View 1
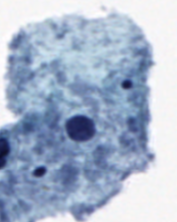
Gynecologic cytology (Pap test).
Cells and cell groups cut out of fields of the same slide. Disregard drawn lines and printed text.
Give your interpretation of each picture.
Shift in flora suggestive of bacterial vaginosis. Category: organism.
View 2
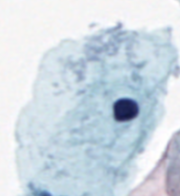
This shows superficial squamous cell(s).
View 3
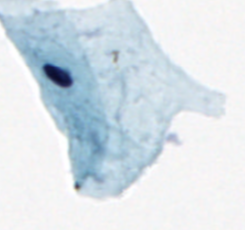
Superficial squamous cell(s).
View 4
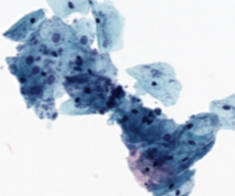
The finding here is shift in flora suggestive of bacterial vaginosis.